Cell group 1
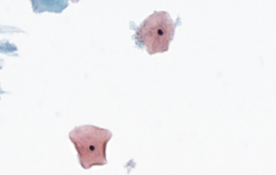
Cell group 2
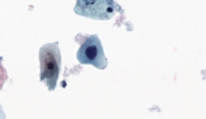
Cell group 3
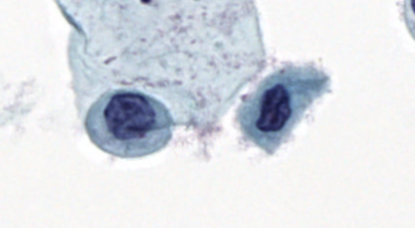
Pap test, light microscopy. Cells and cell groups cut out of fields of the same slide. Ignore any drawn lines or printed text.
Cell group 1: superficial squamous cell(s)
Cell group 2: LSIL
Cell group 3: high-grade squamous intraepithelial lesion (HSIL)